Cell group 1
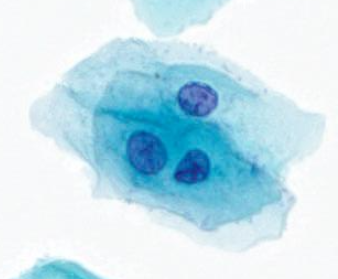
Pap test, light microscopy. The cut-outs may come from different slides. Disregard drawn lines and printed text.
Intermediate squamous cell(s).
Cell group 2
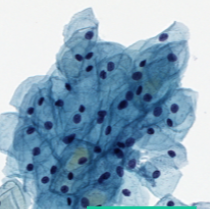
Seen here: intermediate squamous cell(s) (category: normal cellular component).
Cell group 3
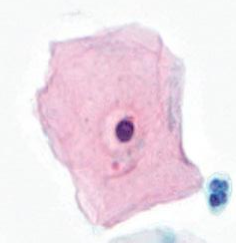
Seen here: superficial squamous cell(s) (category: normal cellular component).
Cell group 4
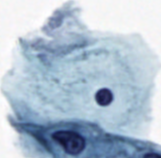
Read as intermediate squamous cell(s).